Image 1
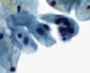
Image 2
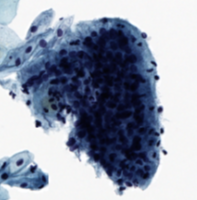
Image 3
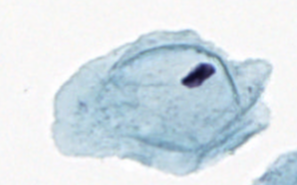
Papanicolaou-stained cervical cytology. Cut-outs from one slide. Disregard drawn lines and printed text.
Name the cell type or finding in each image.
Image 1: ASC-US
Image 2: endocervical glandular cell(s)
Image 3: superficial squamous cell(s)